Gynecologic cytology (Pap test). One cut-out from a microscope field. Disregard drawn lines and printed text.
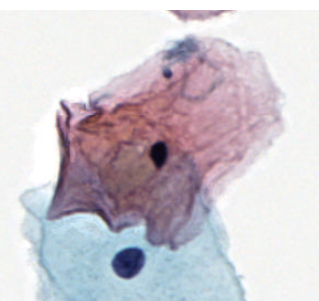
This shows superficial squamous cell(s).